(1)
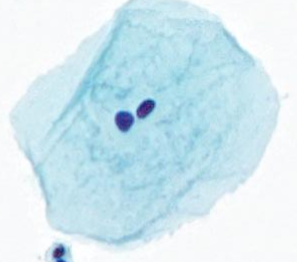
Papanicolaou-stained cervical cytology.
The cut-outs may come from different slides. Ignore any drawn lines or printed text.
This shows superficial squamous cell(s).
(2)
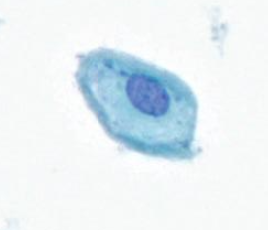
This shows parabasal cell(s).
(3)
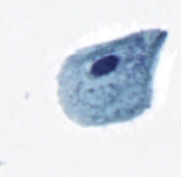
Seen here: intermediate squamous cell(s) (category: normal cellular component).
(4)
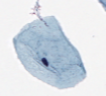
Intermediate squamous cell(s).
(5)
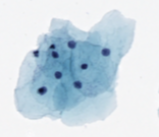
This shows intermediate squamous cell(s).
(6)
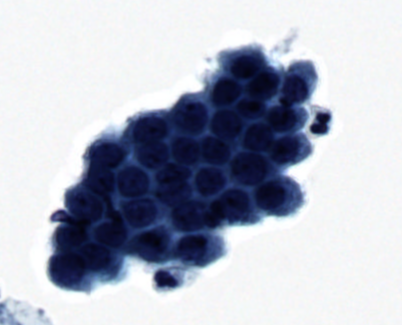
Read as endocervical glandular cell(s).